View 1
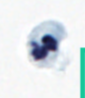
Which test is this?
Cervical cytology, Papanicolaou stain.
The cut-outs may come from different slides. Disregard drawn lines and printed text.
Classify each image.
Interpretation: polymorphonuclear neutrophil(s).
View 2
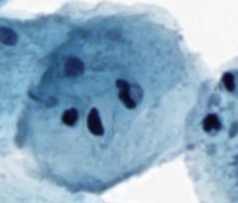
Intermediate squamous cell(s). Category: normal cellular component.
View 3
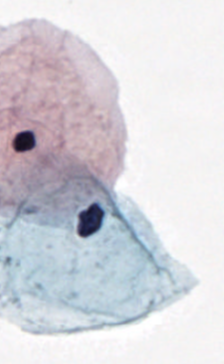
Superficial squamous cell(s).
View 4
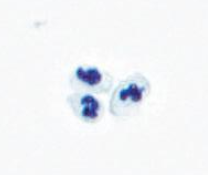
Read as polymorphonuclear neutrophil(s).